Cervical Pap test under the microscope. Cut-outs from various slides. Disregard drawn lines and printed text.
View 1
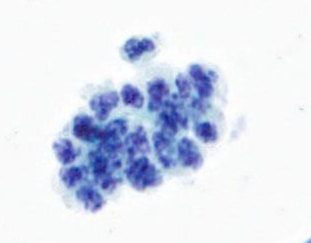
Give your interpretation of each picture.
Polymorphonuclear neutrophil(s).
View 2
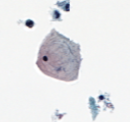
Seen here: superficial squamous cell(s) (category: normal cellular component).
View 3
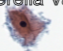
The finding here is Gardnerella vaginalis (shift in flora suggestive of bacterial vaginosis).
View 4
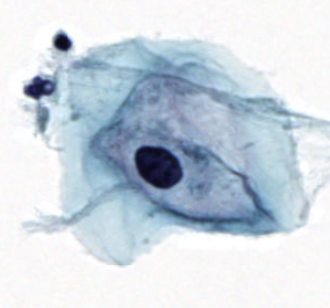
This shows atypical squamous cells of undetermined significance (ASC-US).
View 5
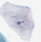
Read as superficial squamous cell(s).
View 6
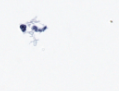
Interpretation: polymorphonuclear neutrophil(s).
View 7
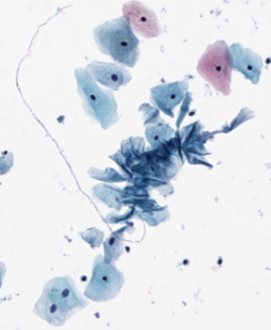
Read as Candida spp.
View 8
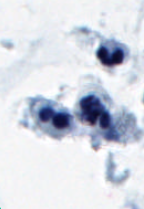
Read as polymorphonuclear neutrophil(s).